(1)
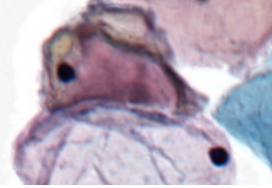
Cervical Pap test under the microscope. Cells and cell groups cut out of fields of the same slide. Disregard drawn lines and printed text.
This shows superficial squamous cell(s).
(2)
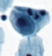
Read as squamous metaplasia.
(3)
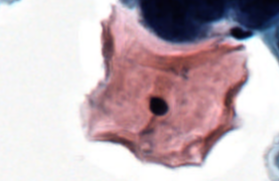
Superficial squamous cell(s).
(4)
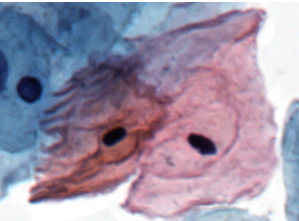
Read as superficial squamous cell(s).
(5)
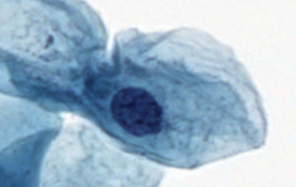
Atypical squamous cells of undetermined significance (ASC-US). Category: epithelial cell abnormality, squamous.
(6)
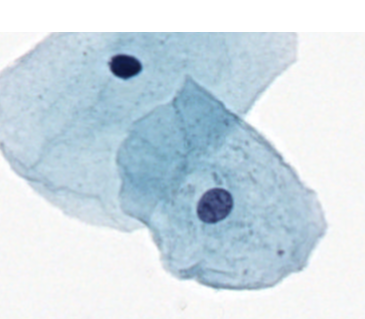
Interpretation: intermediate squamous cell(s).